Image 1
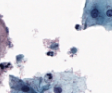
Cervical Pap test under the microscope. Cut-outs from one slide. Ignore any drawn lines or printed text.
Read as Trichomonas vaginalis.
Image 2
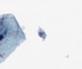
Interpretation: Trichomonas vaginalis.
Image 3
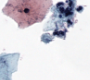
Seen here: Trichomonas vaginalis (category: organism).
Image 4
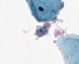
Interpretation: Trichomonas vaginalis.
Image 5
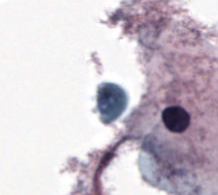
This shows Trichomonas vaginalis.
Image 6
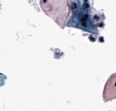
Interpretation: Trichomonas vaginalis.